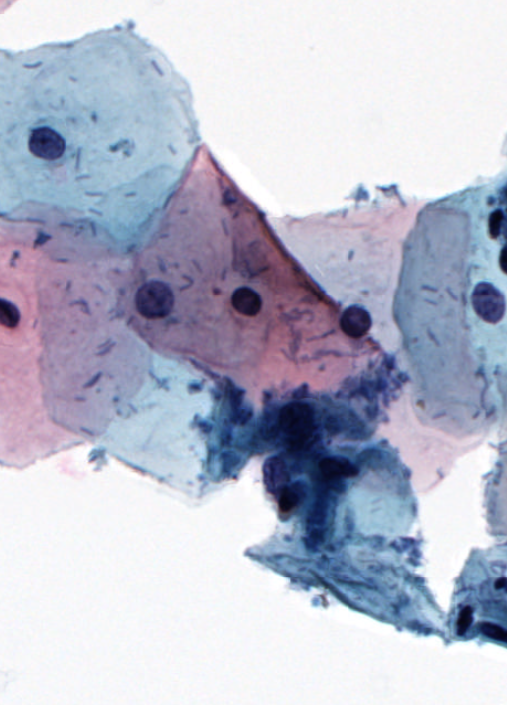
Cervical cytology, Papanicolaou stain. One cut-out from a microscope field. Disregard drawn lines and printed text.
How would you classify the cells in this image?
Read as intermediate squamous cell(s).